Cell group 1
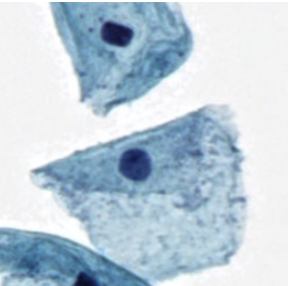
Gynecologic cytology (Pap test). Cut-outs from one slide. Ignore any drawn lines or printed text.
Intermediate squamous cell(s). Category: normal cellular component.
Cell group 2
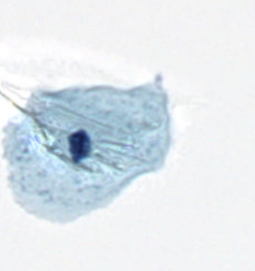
Superficial squamous cell(s). Category: normal cellular component.
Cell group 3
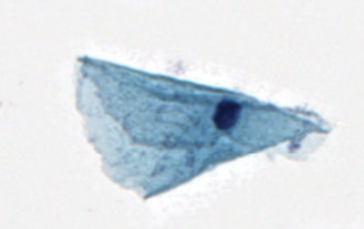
Superficial squamous cell(s). Category: normal cellular component.
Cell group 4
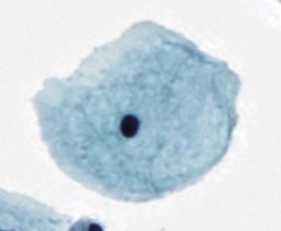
Superficial squamous cell(s).
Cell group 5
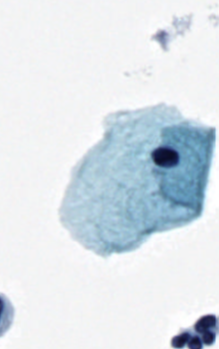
Intermediate squamous cell(s).